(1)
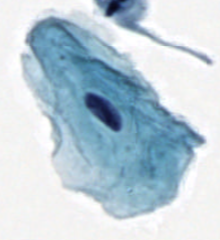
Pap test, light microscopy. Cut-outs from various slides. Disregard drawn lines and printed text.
Finding: superficial squamous cell(s)
Category: normal cellular component
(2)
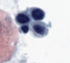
Finding: high-grade squamous intraepithelial lesion (HSIL)
Category: epithelial cell abnormality, squamous
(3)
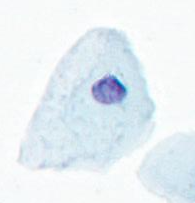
Finding: intermediate squamous cell(s)
Category: normal cellular component
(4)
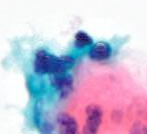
Finding: neutrophil(s)
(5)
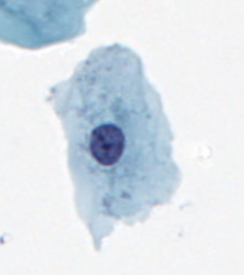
Finding: intermediate squamous cell(s)
Category: normal cellular component
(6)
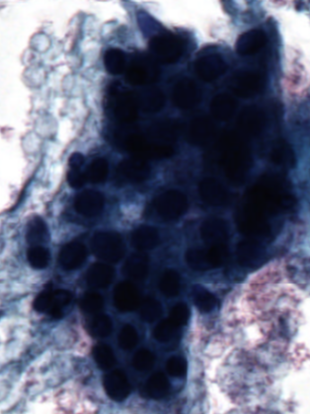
Finding: endocervical glandular cell(s)
Category: normal cellular component
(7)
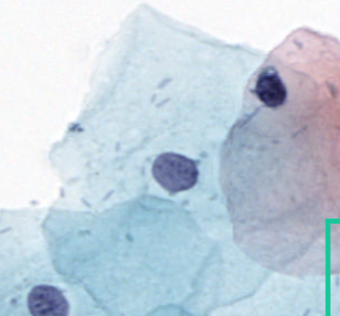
Finding: intermediate squamous cell(s)
Category: normal cellular component
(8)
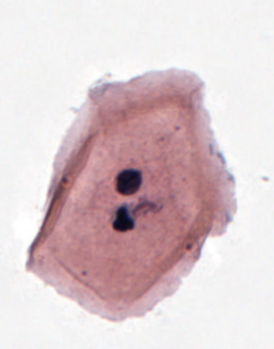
Finding: superficial squamous cell(s)
Category: normal cellular component